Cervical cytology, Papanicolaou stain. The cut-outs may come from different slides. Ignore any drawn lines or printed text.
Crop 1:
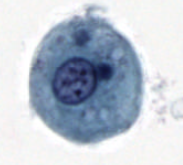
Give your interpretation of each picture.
The finding here is parabasal cell(s).
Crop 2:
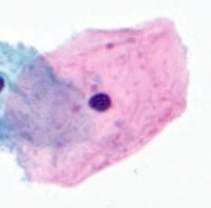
Superficial squamous cell(s). Category: normal cellular component.
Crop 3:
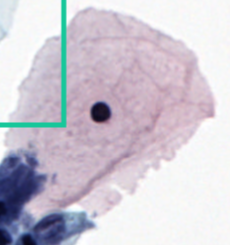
The finding here is superficial squamous cell(s).
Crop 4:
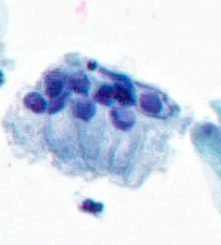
This shows endocervical glandular cell(s).
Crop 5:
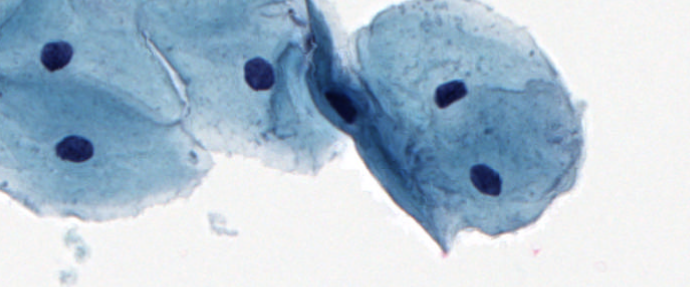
Intermediate squamous cell(s). Category: normal cellular component.